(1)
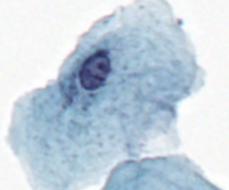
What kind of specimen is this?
Cervical Pap test under the microscope.
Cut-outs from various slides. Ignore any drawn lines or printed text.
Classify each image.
Intermediate squamous cell(s). Category: normal cellular component.
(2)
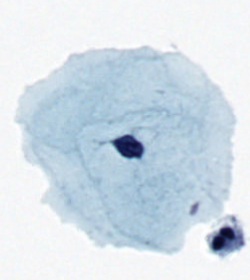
Superficial squamous cell(s).
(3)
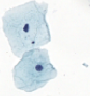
Read as intermediate squamous cell(s).
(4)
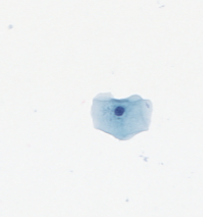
Intermediate squamous cell(s). Category: normal cellular component.
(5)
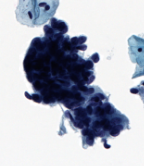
HSIL. Category: epithelial cell abnormality, squamous.